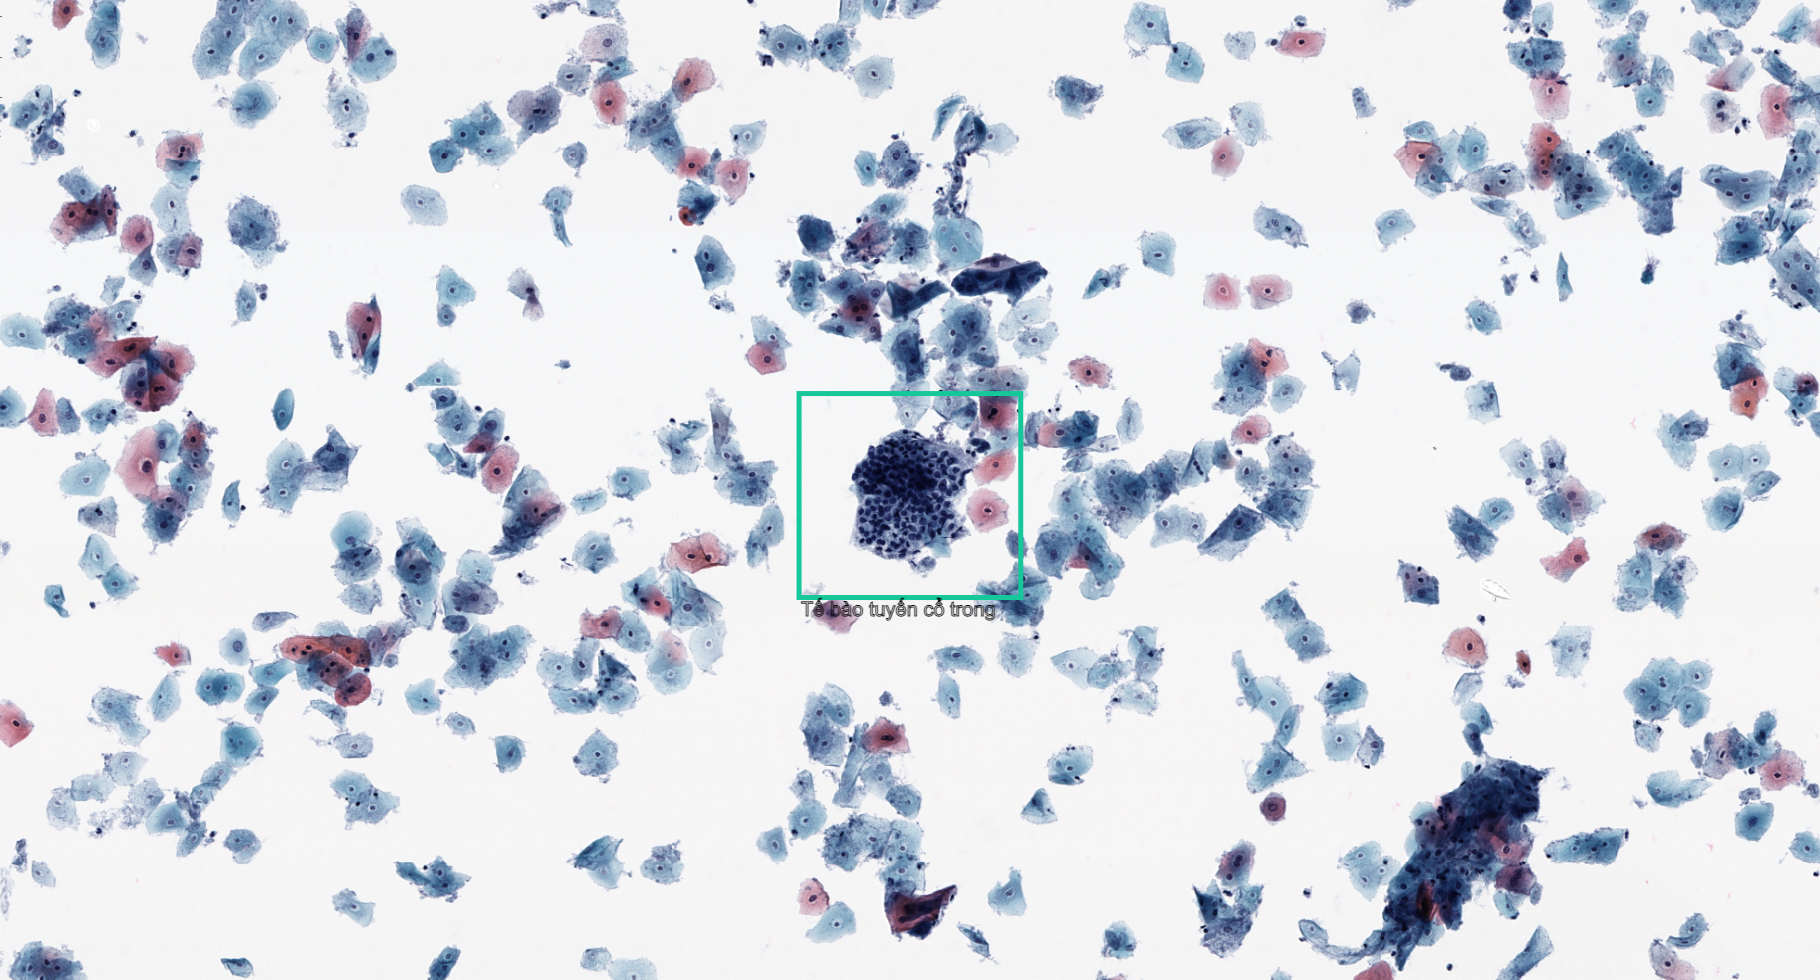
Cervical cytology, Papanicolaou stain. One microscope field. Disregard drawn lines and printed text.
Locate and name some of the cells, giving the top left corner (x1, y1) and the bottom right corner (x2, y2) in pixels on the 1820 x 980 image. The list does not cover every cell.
Squamous cell(s) with a perinuclear halo at x1=304, y1=753, x2=418, y2=857
Squamous cell(s) with a perinuclear halo at x1=389, y1=229, x2=516, y2=346
Squamous cell(s) with a perinuclear halo at x1=700, y1=96, x2=795, y2=174
Endocervical glandular cell(s) at x1=799, y1=394, x2=1021, y2=598
Squamous cell(s) with a perinuclear halo at x1=1147, y1=245, x2=1283, y2=348